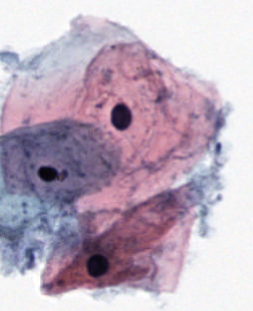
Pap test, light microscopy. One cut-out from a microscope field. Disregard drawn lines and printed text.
Finding: superficial squamous cell(s)
Category: normal cellular component